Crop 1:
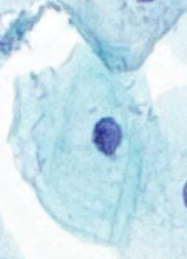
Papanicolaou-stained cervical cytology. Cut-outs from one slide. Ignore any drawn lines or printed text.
Interpretation: superficial squamous cell(s).
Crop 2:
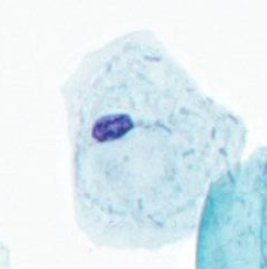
Read as superficial squamous cell(s).
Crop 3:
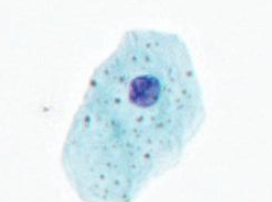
Interpretation: superficial squamous cell(s).
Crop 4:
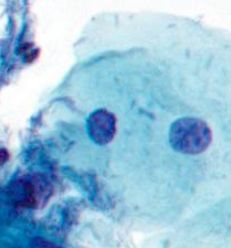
This shows intermediate squamous cell(s).
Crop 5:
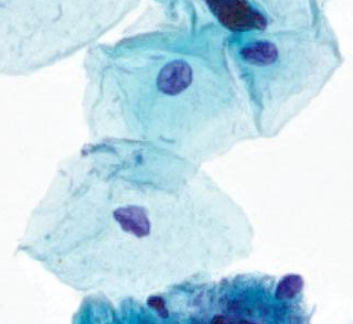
Seen here: superficial squamous cell(s) (category: normal cellular component).
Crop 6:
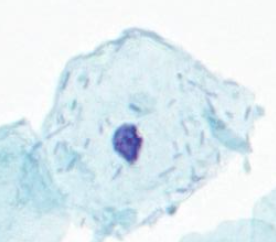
Seen here: superficial squamous cell(s) (category: normal cellular component).